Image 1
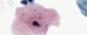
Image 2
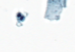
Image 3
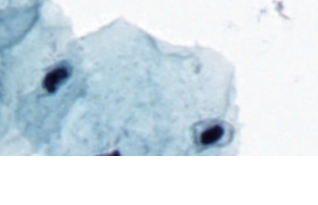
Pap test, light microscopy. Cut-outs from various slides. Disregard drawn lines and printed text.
{"image_1": "superficial squamous cell(s)", "image_2": "neutrophil(s)", "image_3": "superficial squamous cell(s)"}